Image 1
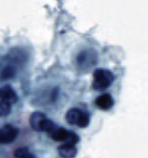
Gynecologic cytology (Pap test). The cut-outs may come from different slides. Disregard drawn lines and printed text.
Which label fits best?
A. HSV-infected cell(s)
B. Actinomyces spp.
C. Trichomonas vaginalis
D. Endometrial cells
C. Trichomonas vaginalis
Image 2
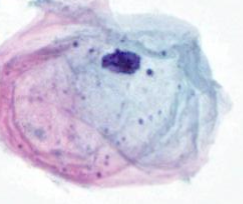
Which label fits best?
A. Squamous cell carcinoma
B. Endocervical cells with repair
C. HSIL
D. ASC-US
D. ASC-US